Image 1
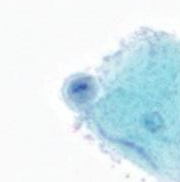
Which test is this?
Gynecologic cytology (Pap test).
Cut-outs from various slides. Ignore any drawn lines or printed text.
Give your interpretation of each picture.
Trichomonas vaginalis.
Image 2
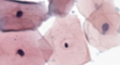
Superficial squamous cell(s).
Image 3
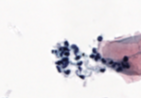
Interpretation: neutrophil(s).
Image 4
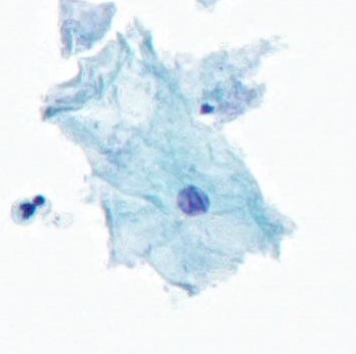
Interpretation: intermediate squamous cell(s).
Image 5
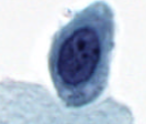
Basal cell(s). Category: normal cellular component.